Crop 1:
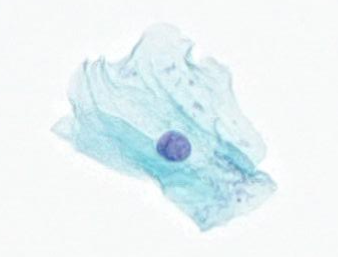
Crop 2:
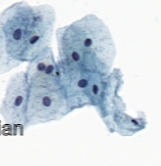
Gynecologic cytology (Pap test).
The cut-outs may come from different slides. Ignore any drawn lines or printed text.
Crop 1: intermediate squamous cell(s)
Crop 2: intermediate squamous cell(s)